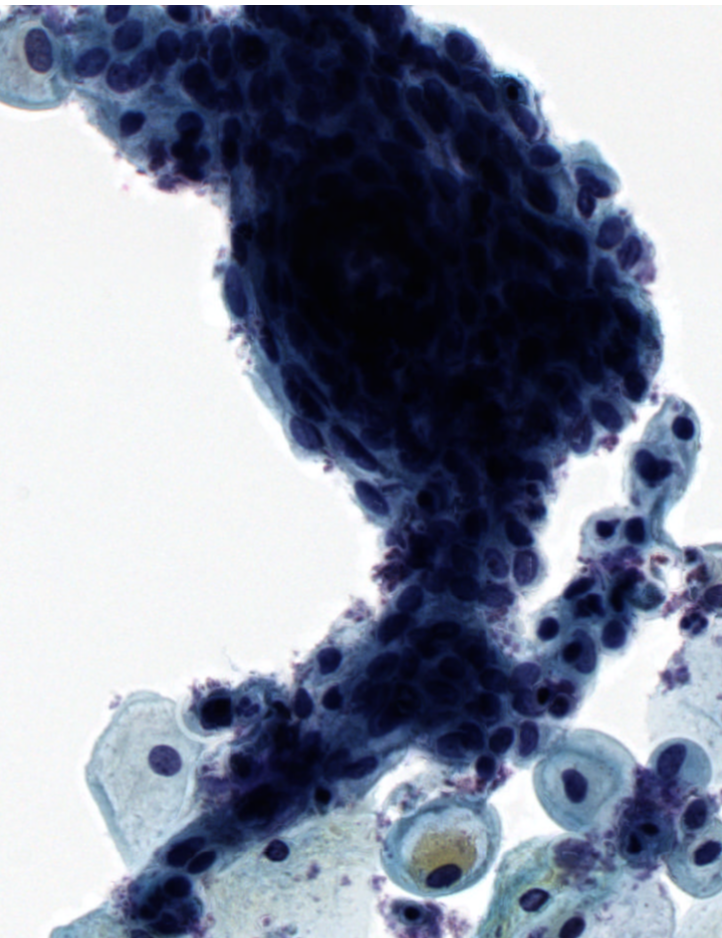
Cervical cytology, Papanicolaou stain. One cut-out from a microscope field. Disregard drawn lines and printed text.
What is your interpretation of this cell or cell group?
HSIL. Category: epithelial cell abnormality, squamous.